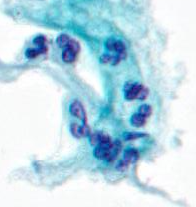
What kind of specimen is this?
Pap test, light microscopy.
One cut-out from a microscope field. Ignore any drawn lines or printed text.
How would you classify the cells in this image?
Interpretation: neutrophil(s).